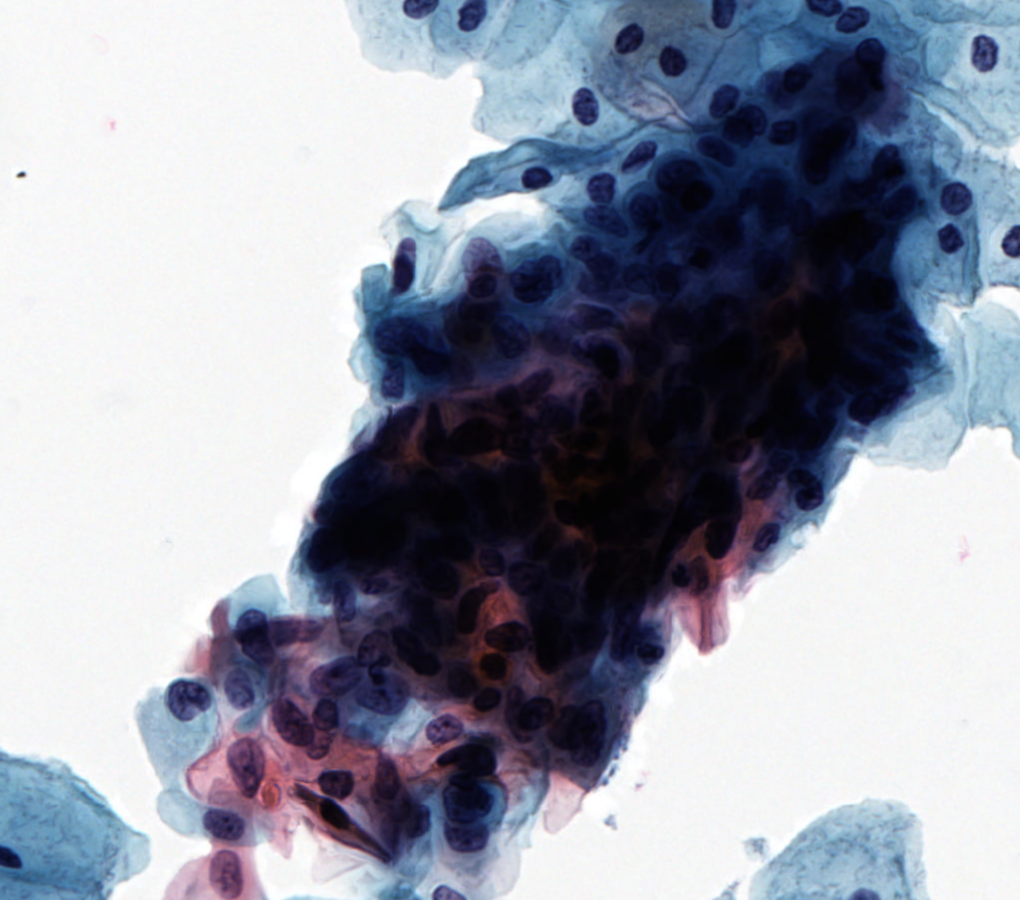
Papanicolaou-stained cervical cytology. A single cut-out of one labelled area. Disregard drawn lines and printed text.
This shows LSIL.